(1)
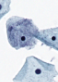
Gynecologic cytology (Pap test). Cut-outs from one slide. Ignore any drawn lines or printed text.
Gardnerella vaginalis (shift in flora suggestive of bacterial vaginosis).
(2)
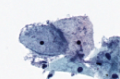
Gardnerella vaginalis (shift in flora suggestive of bacterial vaginosis). Category: organism.
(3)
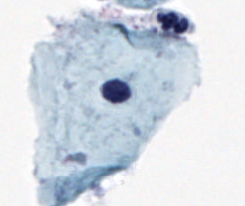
This shows intermediate squamous cell(s).
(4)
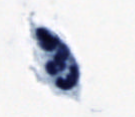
Interpretation: polymorphonuclear neutrophil(s).